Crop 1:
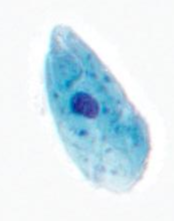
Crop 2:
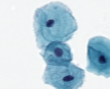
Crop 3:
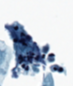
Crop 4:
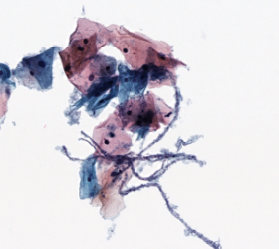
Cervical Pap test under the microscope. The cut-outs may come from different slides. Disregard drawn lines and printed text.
Crop 1: intermediate squamous cell(s)
Crop 2: intermediate squamous cell(s)
Crop 3: polymorphonuclear neutrophil(s)
Crop 4: Candida spp.